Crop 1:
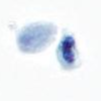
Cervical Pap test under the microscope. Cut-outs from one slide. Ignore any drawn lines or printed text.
The finding here is Trichomonas vaginalis.
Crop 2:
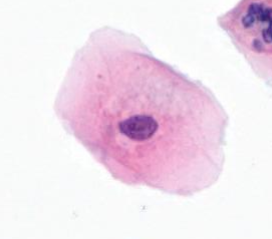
Keratotic change. Category: non-neoplastic finding.
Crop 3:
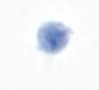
Interpretation: Trichomonas vaginalis.
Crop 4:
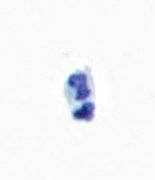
The finding here is polymorphonuclear neutrophil(s).
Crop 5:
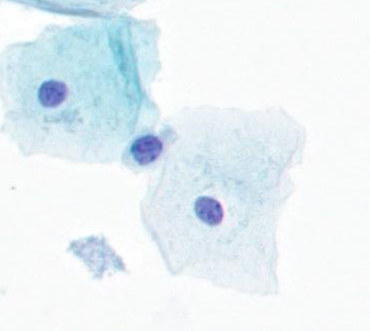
This shows intermediate squamous cell(s).